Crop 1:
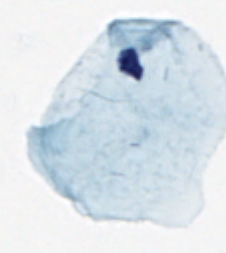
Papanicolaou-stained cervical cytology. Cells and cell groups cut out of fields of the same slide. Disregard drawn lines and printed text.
{"finding": "superficial squamous cell(s)", "category": "normal cellular component"}
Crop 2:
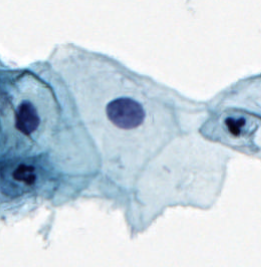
{"finding": "intermediate squamous cell(s)", "category": "normal cellular component"}
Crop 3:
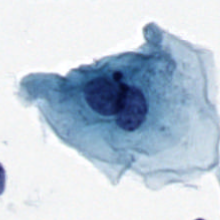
{"finding": "intermediate squamous cell(s)", "category": "normal cellular component"}